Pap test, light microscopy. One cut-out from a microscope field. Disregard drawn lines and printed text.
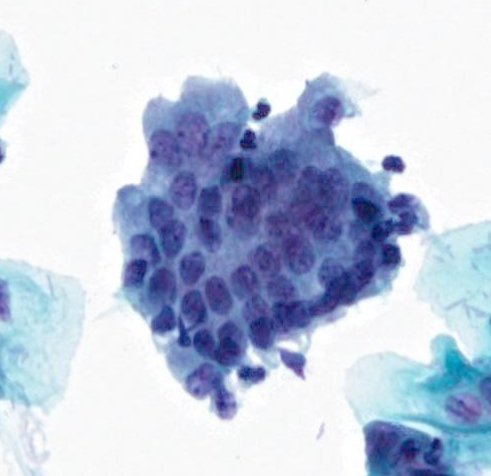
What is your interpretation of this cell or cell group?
Seen here: endocervical glandular cell(s) (category: normal cellular component).